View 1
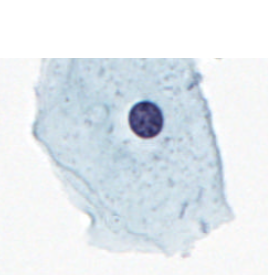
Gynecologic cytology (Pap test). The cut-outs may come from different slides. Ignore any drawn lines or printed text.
Finding: intermediate squamous cell(s)
Category: normal cellular component
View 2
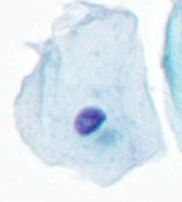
Finding: intermediate squamous cell(s)
Category: normal cellular component
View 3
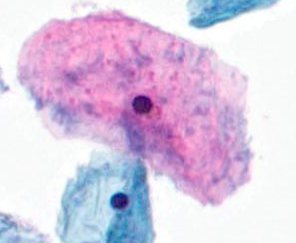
Finding: Gardnerella vaginalis
Category: organism